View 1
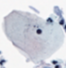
Cervical cytology, Papanicolaou stain.
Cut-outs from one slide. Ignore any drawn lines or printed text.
{"finding": "superficial squamous cell(s)", "category": "normal cellular component"}
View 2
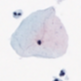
{"finding": "superficial squamous cell(s)", "category": "normal cellular component"}
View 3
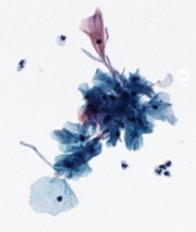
{"finding": "Candida spp.", "category": "organism"}
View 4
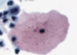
{"finding": "superficial squamous cell(s)", "category": "normal cellular component"}
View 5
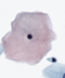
{"finding": "superficial squamous cell(s)", "category": "normal cellular component"}